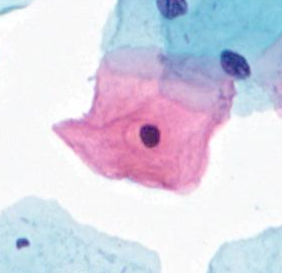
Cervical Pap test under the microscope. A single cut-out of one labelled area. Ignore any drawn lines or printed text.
Read as superficial squamous cell(s).